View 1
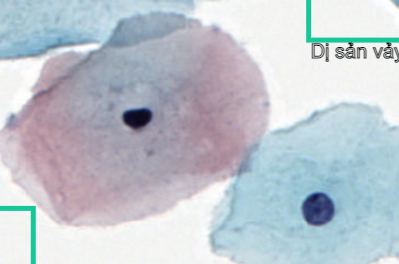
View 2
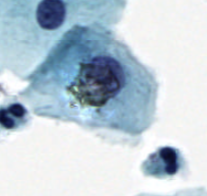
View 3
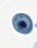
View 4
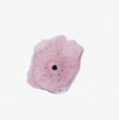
Gynecologic cytology (Pap test).
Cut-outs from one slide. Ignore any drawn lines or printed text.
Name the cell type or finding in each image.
View 1: superficial squamous cell(s)
View 2: intermediate squamous cell(s)
View 3: squamous metaplasia
View 4: superficial squamous cell(s)